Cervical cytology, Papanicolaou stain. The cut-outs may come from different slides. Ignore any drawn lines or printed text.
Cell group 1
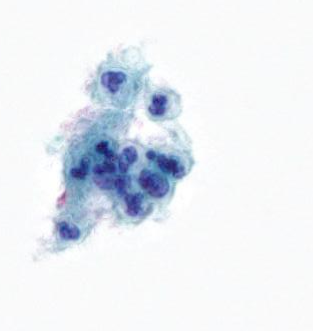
This shows polymorphonuclear neutrophil(s).
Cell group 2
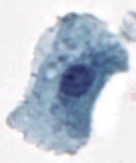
Interpretation: intermediate squamous cell(s).
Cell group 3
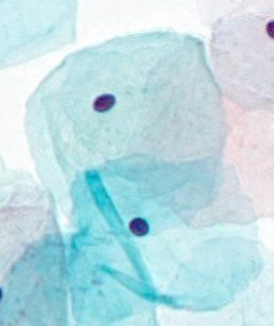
Seen here: superficial squamous cell(s) (category: normal cellular component).
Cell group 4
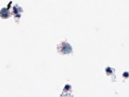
The finding here is Trichomonas vaginalis.
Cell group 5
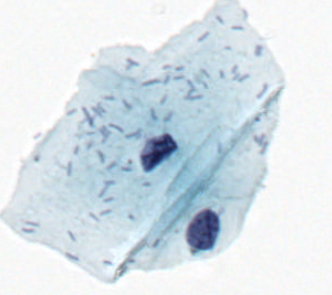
The finding here is intermediate squamous cell(s).